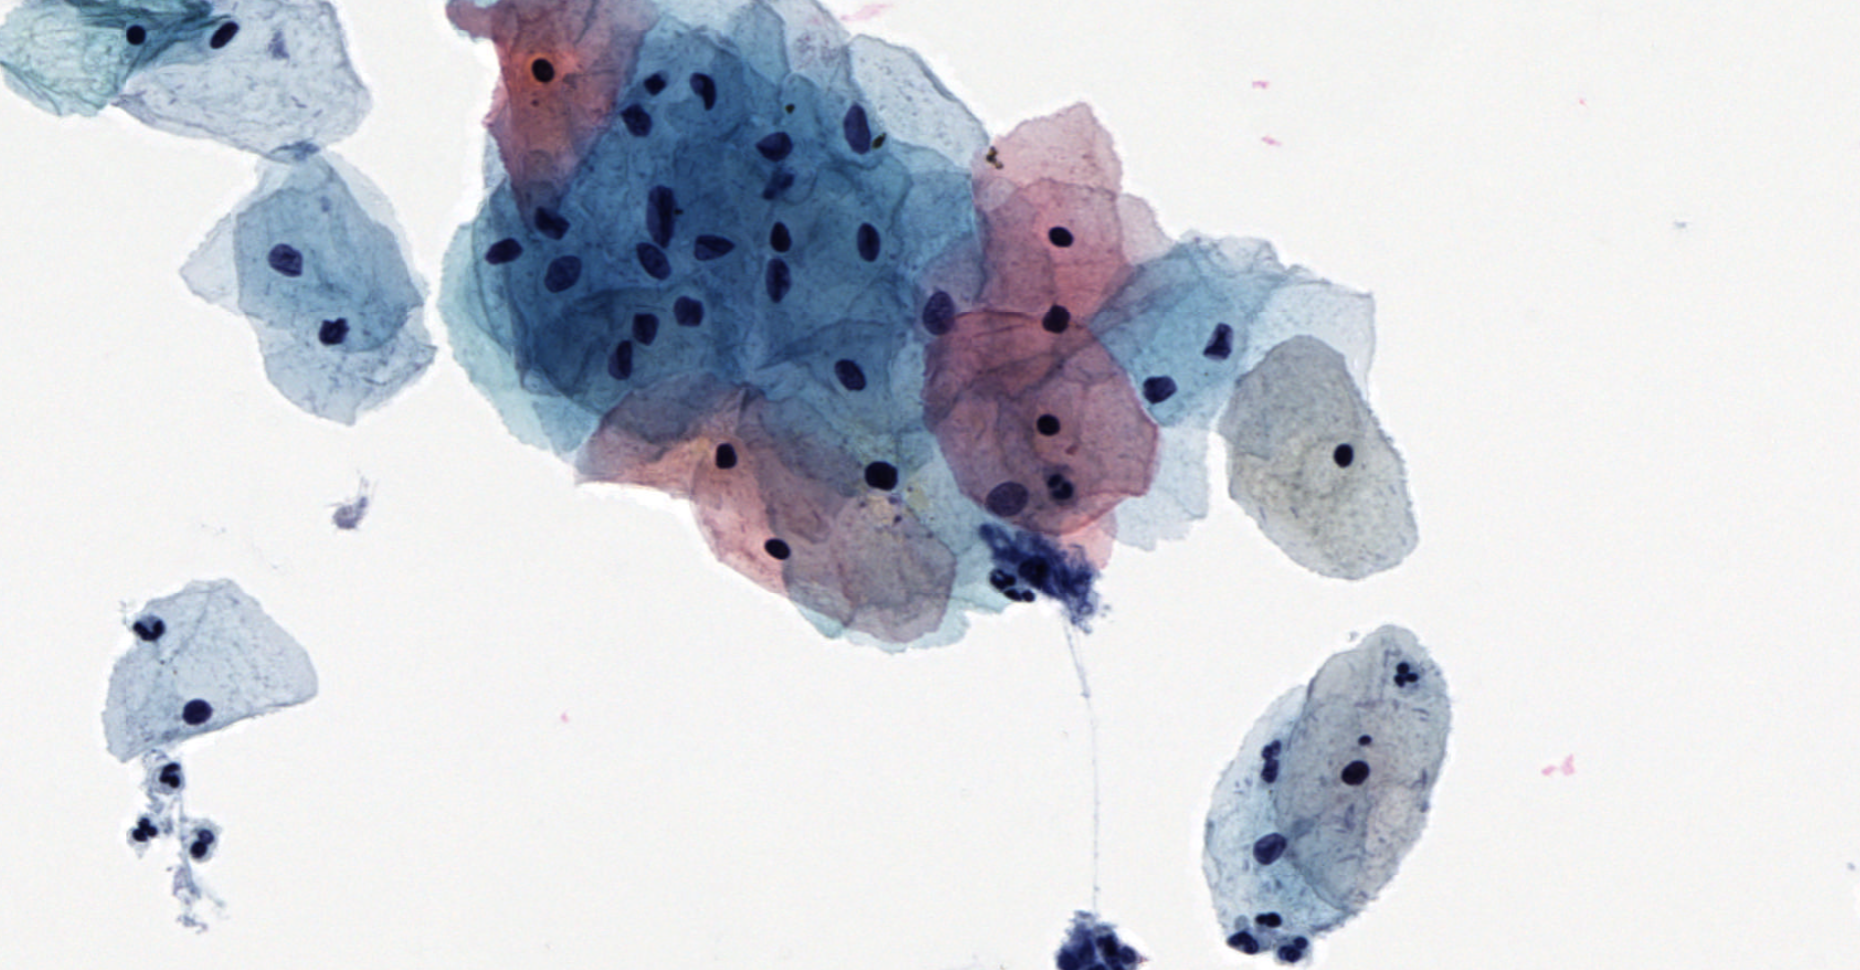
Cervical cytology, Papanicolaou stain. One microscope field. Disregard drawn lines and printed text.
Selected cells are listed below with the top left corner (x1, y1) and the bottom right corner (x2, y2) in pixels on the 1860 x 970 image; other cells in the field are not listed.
- x1=59, y1=565, x2=350, y2=781: superficial squamous cell(s)
- x1=179, y1=158, x2=454, y2=418: intermediate squamous cell(s)
- x1=465, y1=0, x2=688, y2=198: superficial squamous cell(s)
- x1=612, y1=379, x2=852, y2=558: superficial squamous cell(s)
- x1=795, y1=143, x2=1001, y2=327: intermediate squamous cell(s)
- x1=1184, y1=628, x2=1571, y2=965: intermediate squamous cell(s)
- x1=1211, y1=309, x2=1427, y2=602: superficial squamous cell(s)